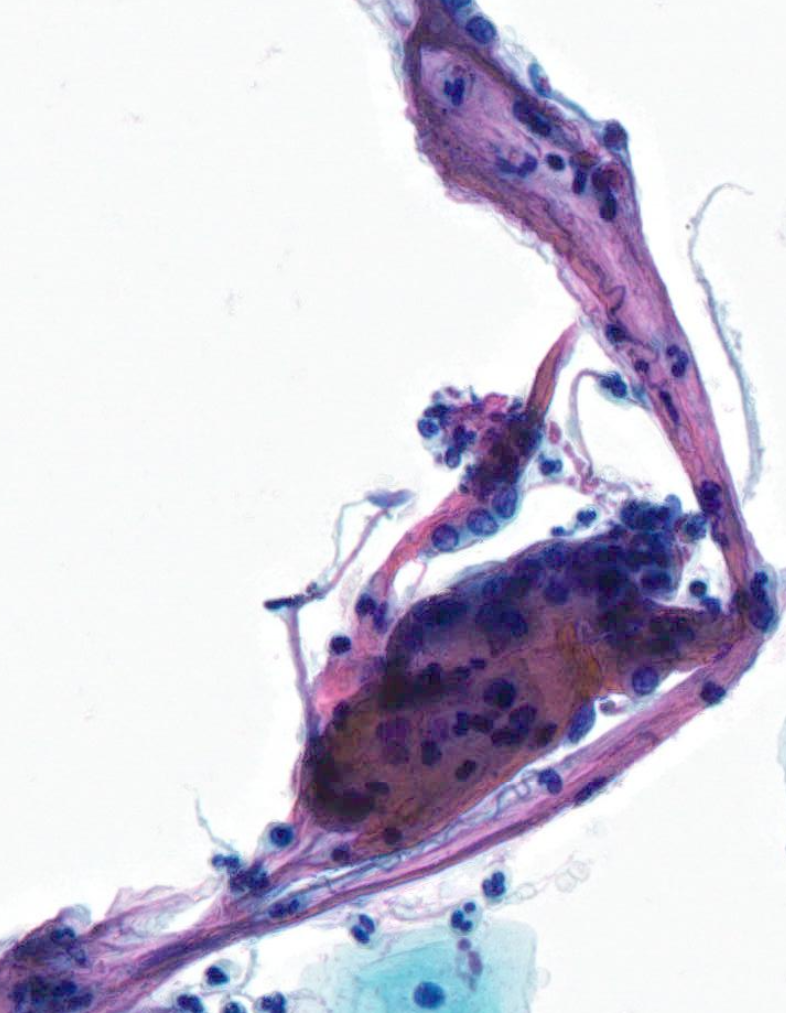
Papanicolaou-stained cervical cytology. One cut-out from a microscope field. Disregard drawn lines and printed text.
{"finding": "neutrophil(s)"}